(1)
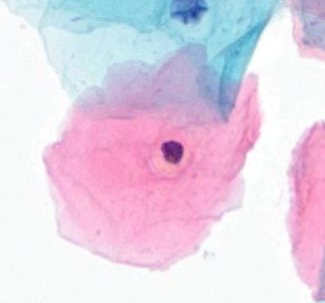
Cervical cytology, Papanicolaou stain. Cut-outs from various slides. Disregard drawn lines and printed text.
This shows superficial squamous cell(s).
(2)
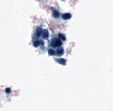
Seen here: high-grade squamous intraepithelial lesion (HSIL) (category: epithelial cell abnormality, squamous).
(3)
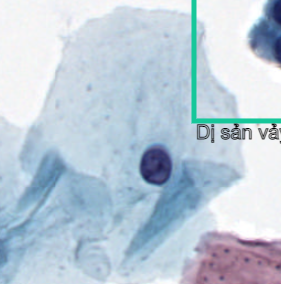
Intermediate squamous cell(s). Category: normal cellular component.
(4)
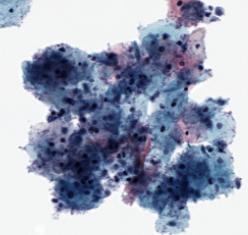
Read as shift in flora suggestive of bacterial vaginosis.